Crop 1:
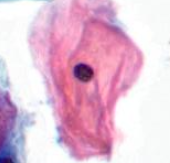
Papanicolaou-stained cervical cytology.
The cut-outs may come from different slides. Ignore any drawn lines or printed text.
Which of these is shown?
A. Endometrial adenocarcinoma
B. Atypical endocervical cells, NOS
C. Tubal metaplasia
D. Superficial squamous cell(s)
D. Superficial squamous cell(s)
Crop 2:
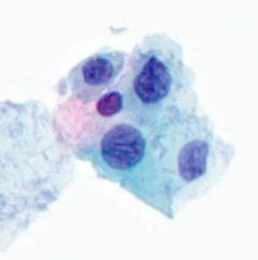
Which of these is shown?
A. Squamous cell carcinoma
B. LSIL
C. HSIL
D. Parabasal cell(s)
B. LSIL
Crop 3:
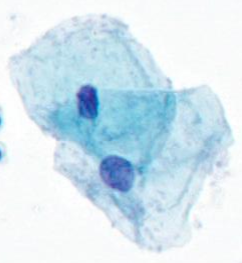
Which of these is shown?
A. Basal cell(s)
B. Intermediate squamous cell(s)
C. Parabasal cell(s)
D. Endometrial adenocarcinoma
B. Intermediate squamous cell(s)